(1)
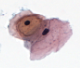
Papanicolaou-stained cervical cytology.
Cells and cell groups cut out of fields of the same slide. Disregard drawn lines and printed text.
Finding: superficial squamous cell(s)
Category: normal cellular component
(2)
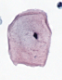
Finding: superficial squamous cell(s)
Category: normal cellular component
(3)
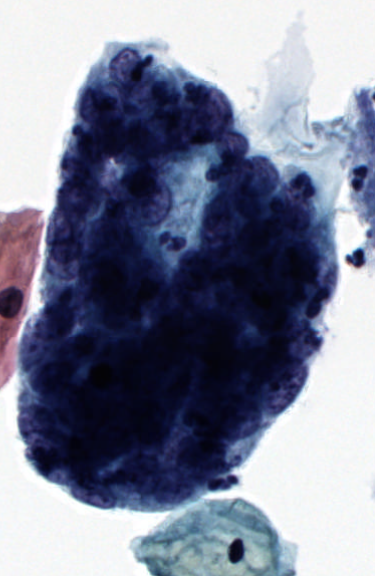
Finding: endometrial cells
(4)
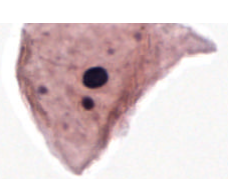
Finding: superficial squamous cell(s)
Category: normal cellular component
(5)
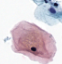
Finding: superficial squamous cell(s)
Category: normal cellular component